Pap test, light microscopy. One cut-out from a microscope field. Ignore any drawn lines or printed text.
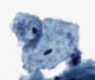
This shows shift in flora suggestive of bacterial vaginosis.